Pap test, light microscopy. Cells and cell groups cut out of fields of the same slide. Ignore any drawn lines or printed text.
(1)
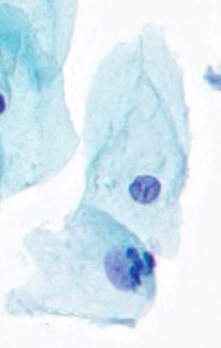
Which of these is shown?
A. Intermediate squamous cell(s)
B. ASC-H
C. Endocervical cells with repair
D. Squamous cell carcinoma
A. Intermediate squamous cell(s)
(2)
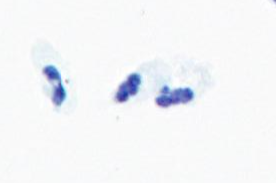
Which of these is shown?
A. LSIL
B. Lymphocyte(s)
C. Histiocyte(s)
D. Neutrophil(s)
D. Neutrophil(s)